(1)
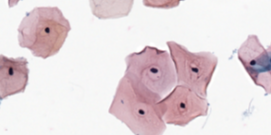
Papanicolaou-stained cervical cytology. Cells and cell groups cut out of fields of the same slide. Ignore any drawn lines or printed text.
Superficial squamous cell(s). Category: normal cellular component.
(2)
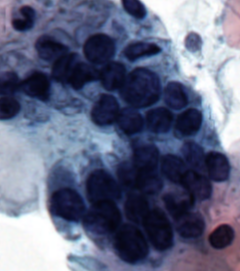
Seen here: endocervical cell(s) (category: normal cellular component).
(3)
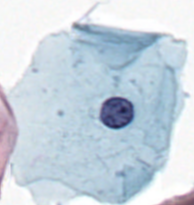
Intermediate squamous cell(s). Category: normal cellular component.
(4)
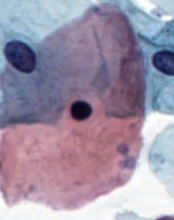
This shows superficial squamous cell(s).
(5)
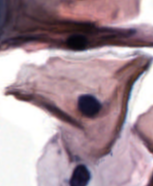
This shows superficial squamous cell(s).
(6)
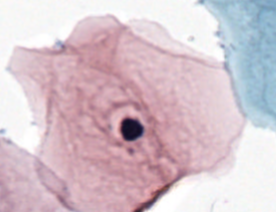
Interpretation: superficial squamous cell(s).